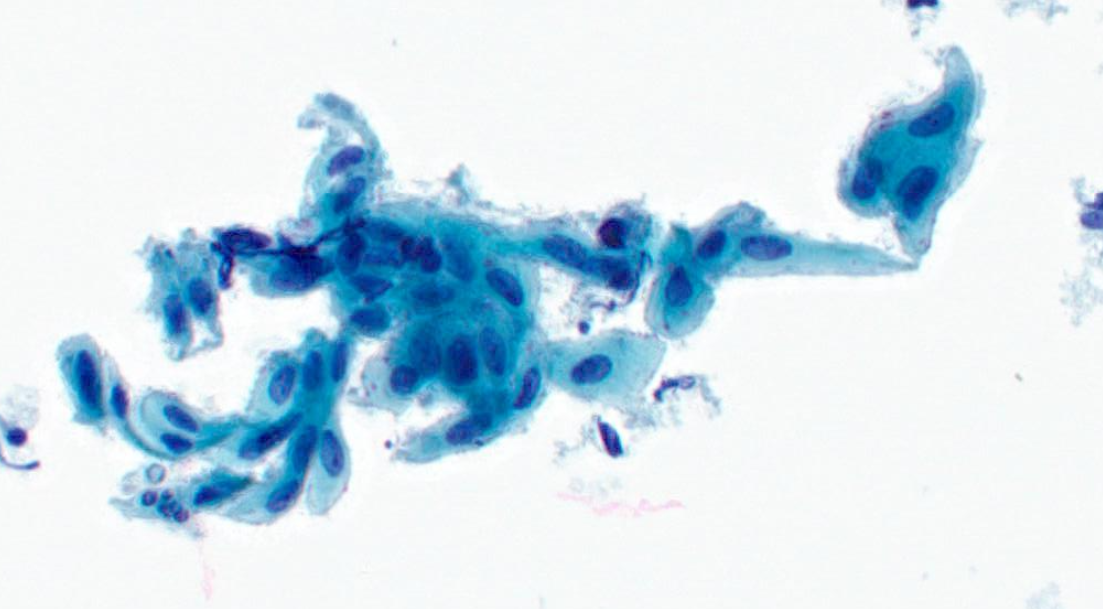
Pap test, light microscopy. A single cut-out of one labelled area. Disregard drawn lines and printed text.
Parabasal cell(s).